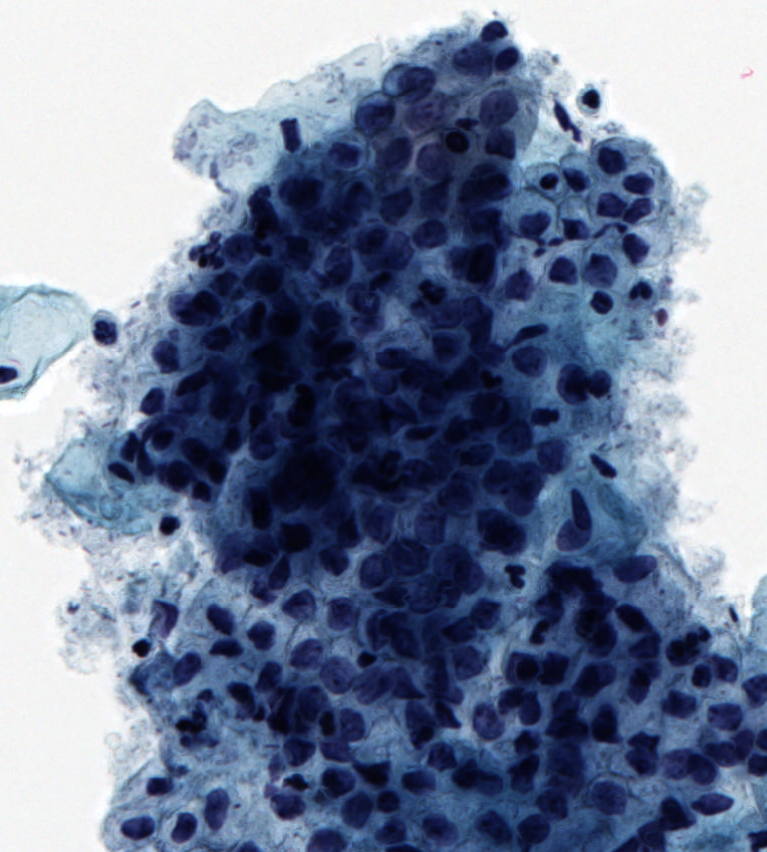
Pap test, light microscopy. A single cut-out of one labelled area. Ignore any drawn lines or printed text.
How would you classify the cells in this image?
Endocervical cell(s). Category: normal cellular component.